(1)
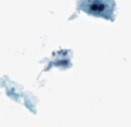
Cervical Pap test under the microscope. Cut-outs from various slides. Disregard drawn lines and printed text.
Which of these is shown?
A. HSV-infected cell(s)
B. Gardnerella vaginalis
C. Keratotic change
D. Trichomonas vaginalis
D. Trichomonas vaginalis
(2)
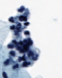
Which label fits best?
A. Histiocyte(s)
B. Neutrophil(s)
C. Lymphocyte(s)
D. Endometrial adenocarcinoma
B. Neutrophil(s)
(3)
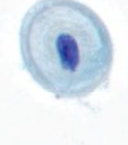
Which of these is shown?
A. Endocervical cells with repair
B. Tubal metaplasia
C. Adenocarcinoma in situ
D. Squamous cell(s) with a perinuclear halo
D. Squamous cell(s) with a perinuclear halo